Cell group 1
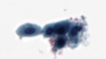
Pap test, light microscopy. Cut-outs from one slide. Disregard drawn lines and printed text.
Finding: parabasal cell(s)
Category: normal cellular component
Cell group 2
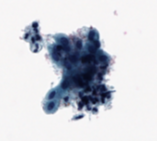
Finding: parabasal cell(s)
Category: normal cellular component
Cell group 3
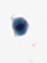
Finding: basal cell(s)
Category: normal cellular component
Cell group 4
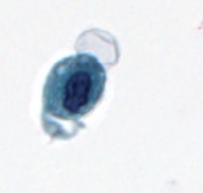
Finding: parabasal cell(s)
Category: normal cellular component
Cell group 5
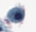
Finding: parabasal cell(s)
Category: normal cellular component
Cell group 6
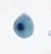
Finding: parabasal cell(s)
Category: normal cellular component